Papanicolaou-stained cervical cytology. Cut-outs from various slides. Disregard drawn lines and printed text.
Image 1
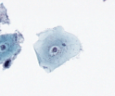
The finding here is squamous cell(s) with a perinuclear halo.
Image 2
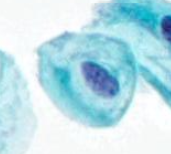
Interpretation: squamous metaplasia.
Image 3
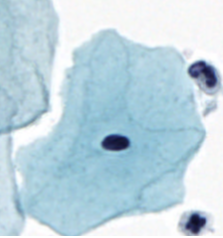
Superficial squamous cell(s). Category: normal cellular component.
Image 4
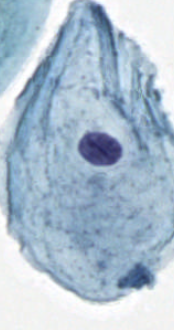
This shows intermediate squamous cell(s).
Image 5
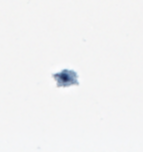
Trichomonas vaginalis.
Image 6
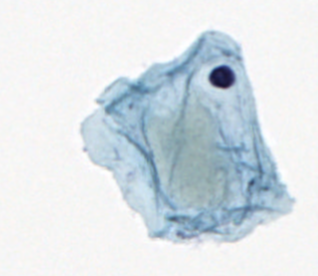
Superficial squamous cell(s). Category: normal cellular component.
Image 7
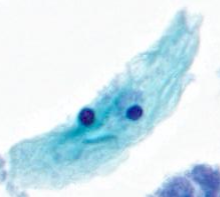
Intermediate squamous cell(s). Category: normal cellular component.
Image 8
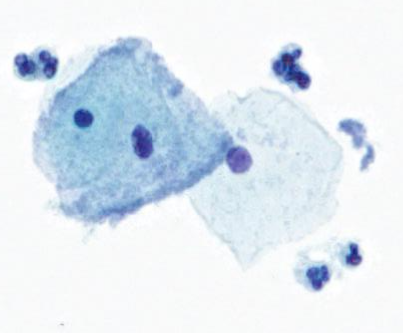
The finding here is shift in flora suggestive of bacterial vaginosis.